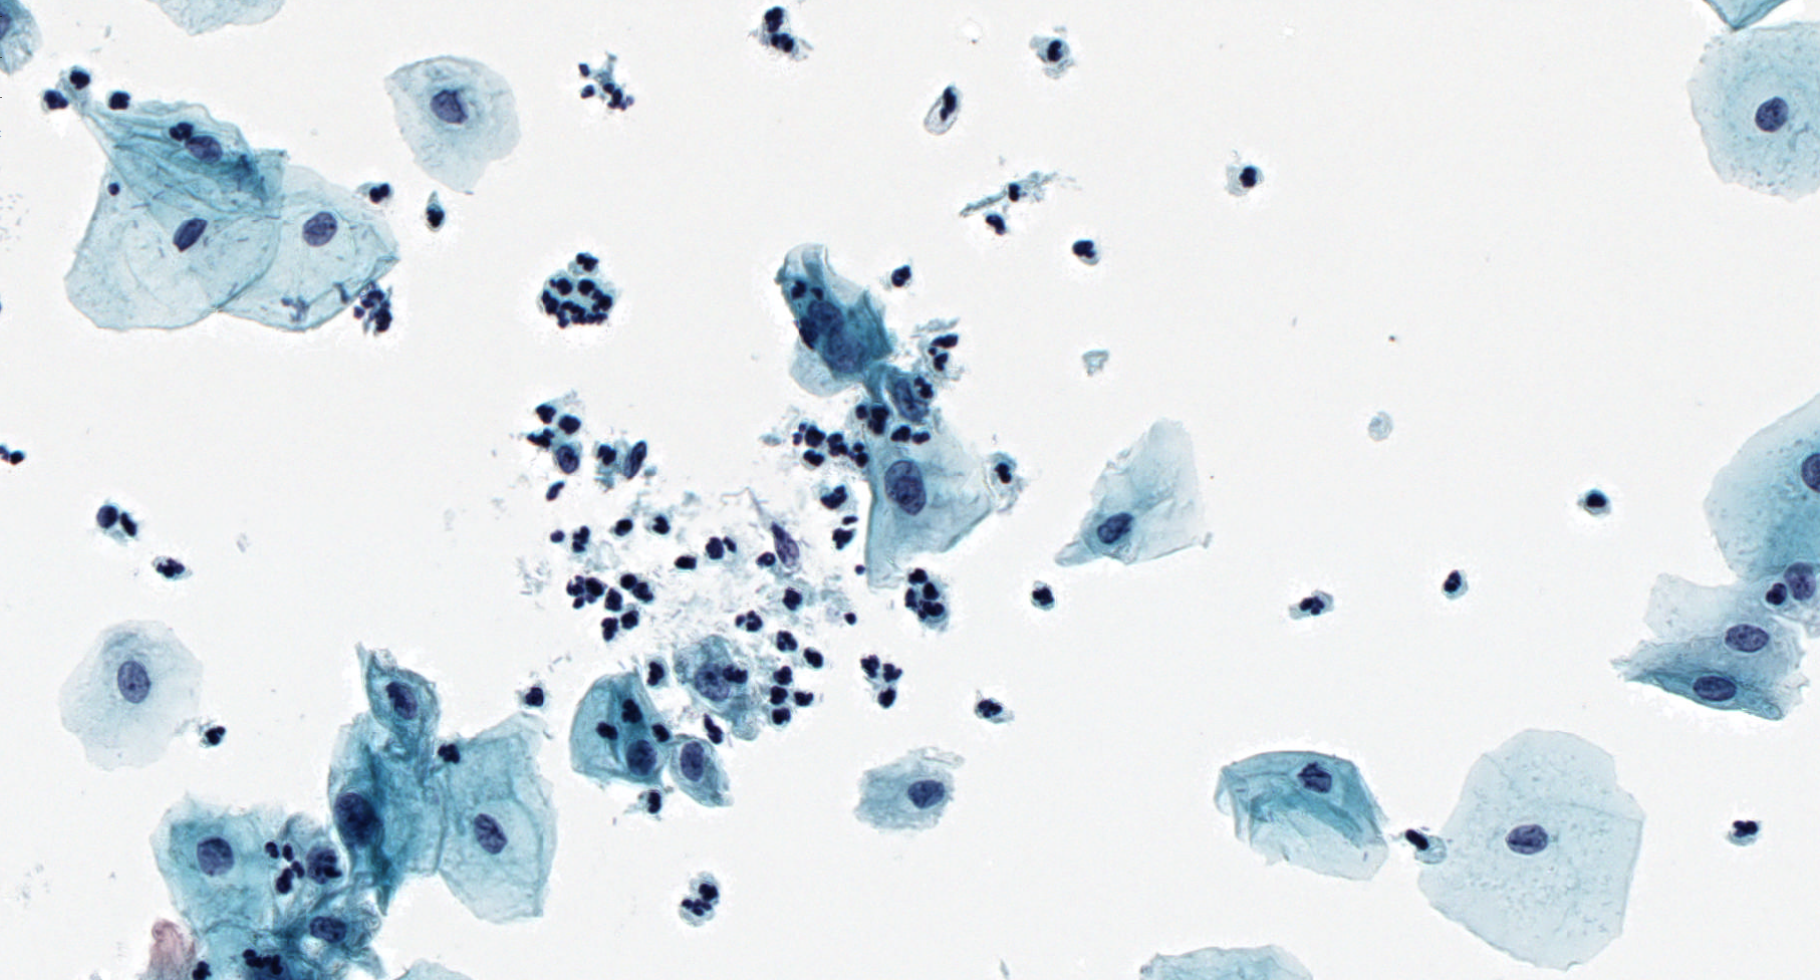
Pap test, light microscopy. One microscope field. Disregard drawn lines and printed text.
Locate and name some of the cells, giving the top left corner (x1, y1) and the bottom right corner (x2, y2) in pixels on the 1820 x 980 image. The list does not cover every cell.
- x1=29, y1=599, x2=213, y2=773: intermediate squamous cell(s)
- x1=39, y1=96, x2=286, y2=355: intermediate squamous cell(s)
- x1=125, y1=783, x2=299, y2=960: intermediate squamous cell(s)
- x1=357, y1=41, x2=565, y2=220: intermediate squamous cell(s)
- x1=401, y1=715, x2=587, y2=949: intermediate squamous cell(s)
- x1=816, y1=730, x2=1016, y2=857: intermediate squamous cell(s)
- x1=831, y1=401, x2=1009, y2=590: intermediate squamous cell(s)
- x1=1029, y1=390, x2=1227, y2=616: intermediate squamous cell(s)
- x1=1199, y1=712, x2=1408, y2=908: intermediate squamous cell(s)
- x1=1409, y1=702, x2=1665, y2=980: intermediate squamous cell(s)